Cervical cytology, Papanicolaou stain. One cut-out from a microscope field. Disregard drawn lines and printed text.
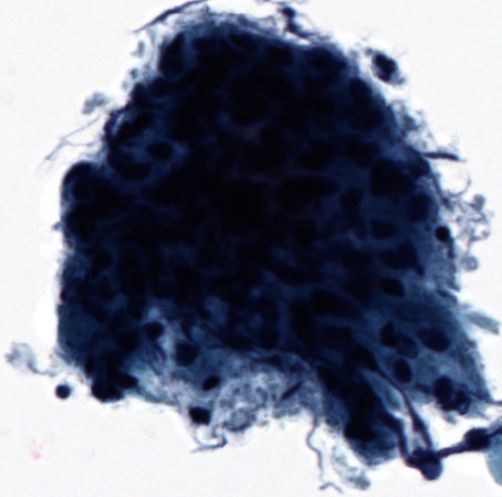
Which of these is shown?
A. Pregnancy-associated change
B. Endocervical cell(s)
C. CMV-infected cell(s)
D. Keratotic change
B. Endocervical cell(s)